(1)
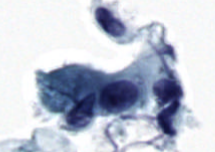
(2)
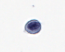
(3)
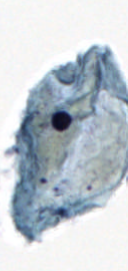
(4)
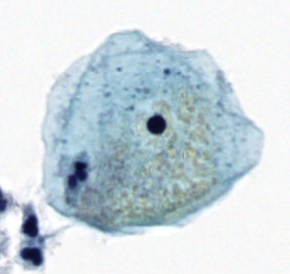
Papanicolaou-stained cervical cytology.
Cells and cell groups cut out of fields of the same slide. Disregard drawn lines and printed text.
Image 1: high-grade squamous intraepithelial lesion (HSIL)
Image 2: atypical squamous cells, cannot exclude HSIL (ASC-H)
Image 3: superficial squamous cell(s)
Image 4: superficial squamous cell(s)